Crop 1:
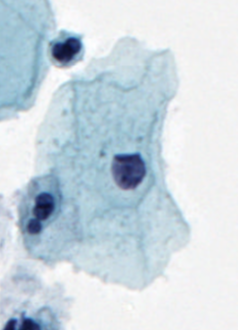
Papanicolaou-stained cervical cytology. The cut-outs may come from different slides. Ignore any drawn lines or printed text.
{"finding": "intermediate squamous cell(s)", "category": "normal cellular component"}
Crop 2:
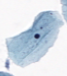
{"finding": "superficial squamous cell(s)", "category": "normal cellular component"}
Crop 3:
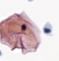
{"finding": "superficial squamous cell(s)", "category": "normal cellular component"}
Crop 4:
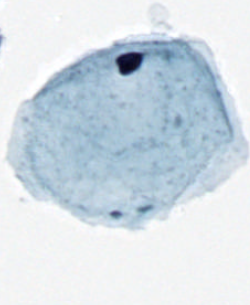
{"finding": "superficial squamous cell(s)", "category": "normal cellular component"}
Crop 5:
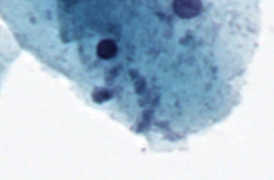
{"finding": "superficial squamous cell(s)", "category": "normal cellular component"}